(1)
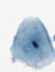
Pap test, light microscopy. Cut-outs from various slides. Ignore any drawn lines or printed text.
Finding: superficial squamous cell(s)
Category: normal cellular component
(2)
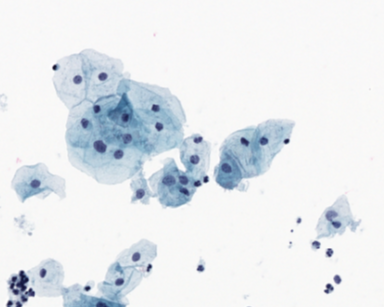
Finding: intermediate squamous cell(s)
Category: normal cellular component
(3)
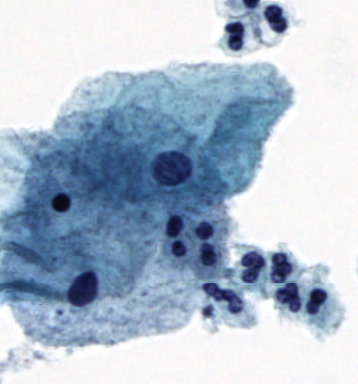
Finding: intermediate squamous cell(s)
Category: normal cellular component